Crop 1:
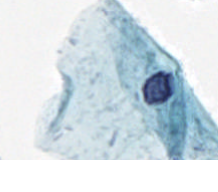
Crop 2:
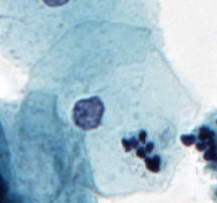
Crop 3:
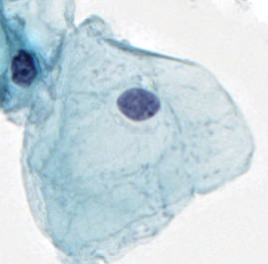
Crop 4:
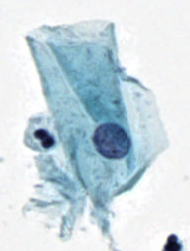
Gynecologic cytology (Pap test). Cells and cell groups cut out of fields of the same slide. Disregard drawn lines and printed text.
{"crop_1": "intermediate squamous cell(s)", "crop_2": "intermediate squamous cell(s)", "crop_3": "intermediate squamous cell(s)", "crop_4": "intermediate squamous cell(s)"}